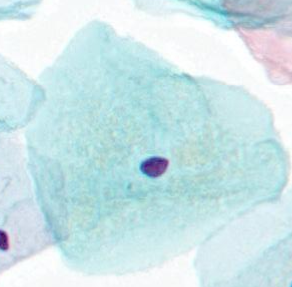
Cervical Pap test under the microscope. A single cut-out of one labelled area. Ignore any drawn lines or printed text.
Superficial squamous cell(s). Category: normal cellular component.